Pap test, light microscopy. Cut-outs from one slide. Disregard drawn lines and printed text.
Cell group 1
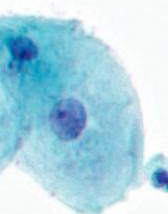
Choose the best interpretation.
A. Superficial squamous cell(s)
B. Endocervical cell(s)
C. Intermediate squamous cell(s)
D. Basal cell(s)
C. Intermediate squamous cell(s)
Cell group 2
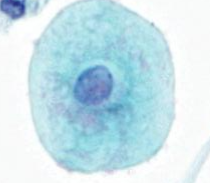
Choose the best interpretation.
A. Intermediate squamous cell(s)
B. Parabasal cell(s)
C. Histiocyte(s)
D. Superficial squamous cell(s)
A. Intermediate squamous cell(s)
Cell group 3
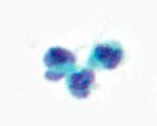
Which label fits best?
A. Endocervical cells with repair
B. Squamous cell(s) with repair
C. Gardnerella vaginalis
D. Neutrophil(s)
D. Neutrophil(s)